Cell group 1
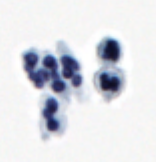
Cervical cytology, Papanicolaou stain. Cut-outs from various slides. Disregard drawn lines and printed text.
The finding here is neutrophil(s).
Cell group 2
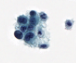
Seen here: ASC-H (category: epithelial cell abnormality, squamous).
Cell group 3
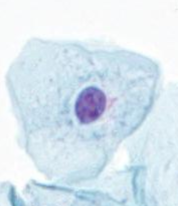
This shows intermediate squamous cell(s).
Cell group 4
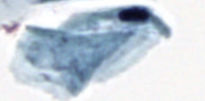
Intermediate squamous cell(s).
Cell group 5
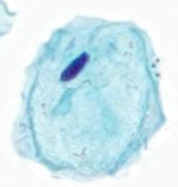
The finding here is superficial squamous cell(s).
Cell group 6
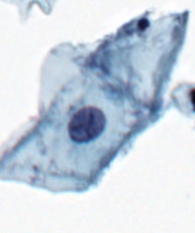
Intermediate squamous cell(s). Category: normal cellular component.
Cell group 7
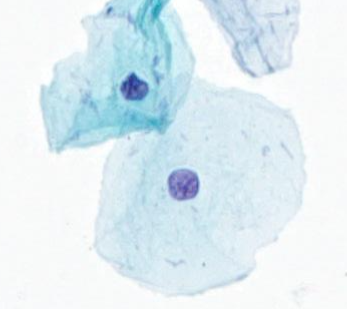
This shows intermediate squamous cell(s).
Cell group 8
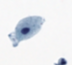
This shows squamous metaplasia.